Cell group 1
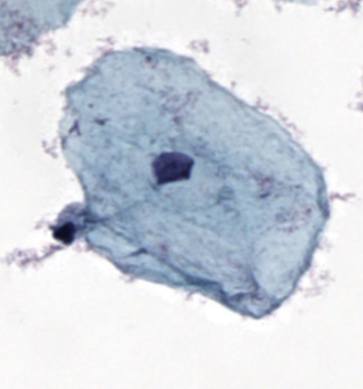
Gynecologic cytology (Pap test).
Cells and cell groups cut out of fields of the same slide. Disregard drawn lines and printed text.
The finding here is intermediate squamous cell(s).
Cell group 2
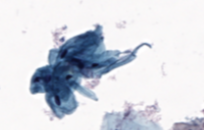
Interpretation: intermediate squamous cell(s).
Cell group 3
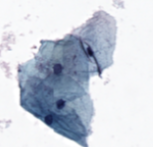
The finding here is intermediate squamous cell(s).
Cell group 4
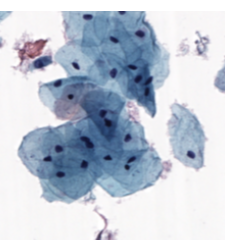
Intermediate squamous cell(s).
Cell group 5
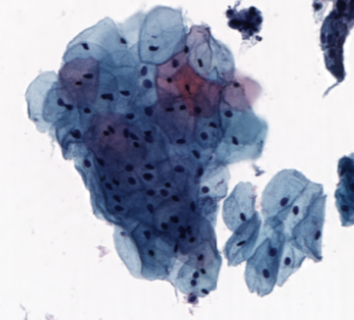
Seen here: intermediate squamous cell(s) (category: normal cellular component).
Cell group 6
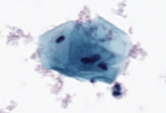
Interpretation: intermediate squamous cell(s).